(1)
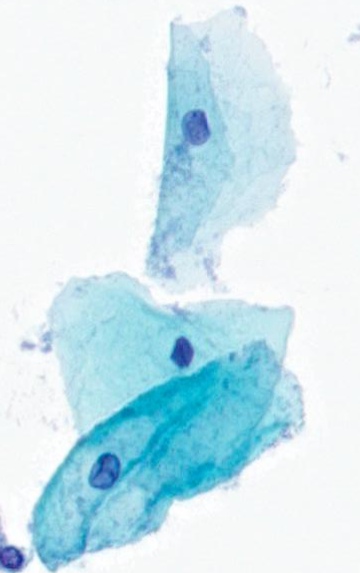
Gynecologic cytology (Pap test).
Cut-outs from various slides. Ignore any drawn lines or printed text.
Intermediate squamous cell(s). Category: normal cellular component.
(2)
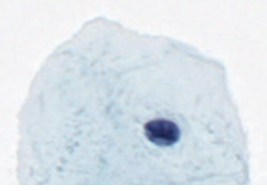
Intermediate squamous cell(s). Category: normal cellular component.
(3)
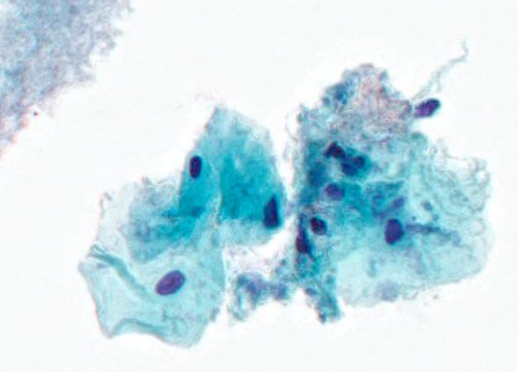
This shows intermediate squamous cell(s).
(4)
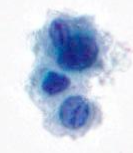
High-grade squamous intraepithelial lesion (HSIL). Category: epithelial cell abnormality, squamous.
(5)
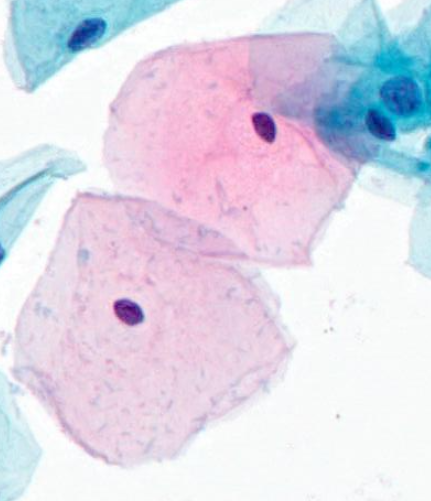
The finding here is superficial squamous cell(s).